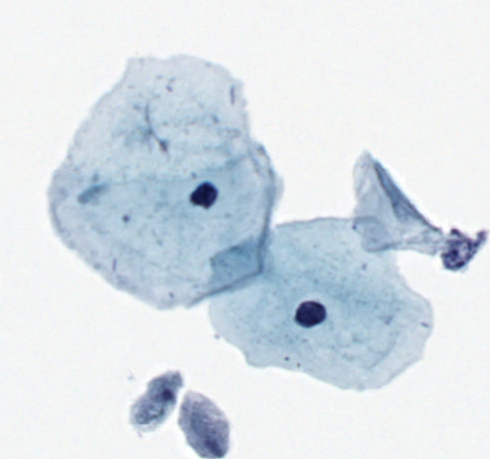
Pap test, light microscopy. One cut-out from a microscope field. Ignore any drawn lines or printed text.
Read as superficial squamous cell(s).